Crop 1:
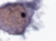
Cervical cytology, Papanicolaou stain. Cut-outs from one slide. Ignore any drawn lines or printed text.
Finding: superficial squamous cell(s)
Category: normal cellular component
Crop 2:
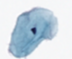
Finding: superficial squamous cell(s)
Category: normal cellular component